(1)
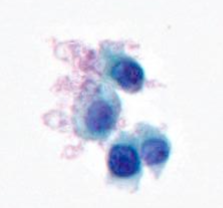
Pap test, light microscopy.
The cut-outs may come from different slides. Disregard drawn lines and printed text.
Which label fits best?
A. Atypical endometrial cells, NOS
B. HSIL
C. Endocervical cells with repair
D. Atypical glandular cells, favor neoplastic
B. HSIL
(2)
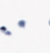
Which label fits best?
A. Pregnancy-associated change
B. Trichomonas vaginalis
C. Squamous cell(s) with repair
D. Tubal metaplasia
B. Trichomonas vaginalis